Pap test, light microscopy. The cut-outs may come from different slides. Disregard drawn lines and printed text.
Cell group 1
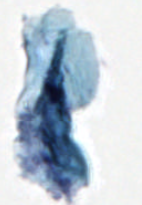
Seen here: superficial squamous cell(s) (category: normal cellular component).
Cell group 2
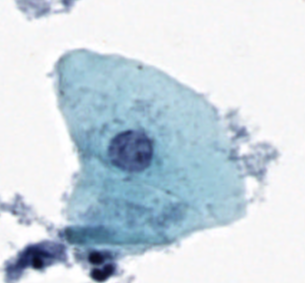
The finding here is intermediate squamous cell(s).
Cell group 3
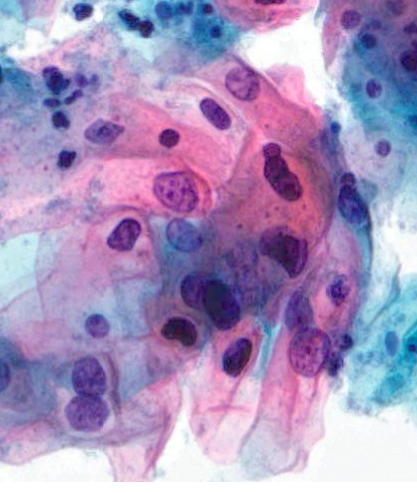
The finding here is low-grade squamous intraepithelial lesion (LSIL).
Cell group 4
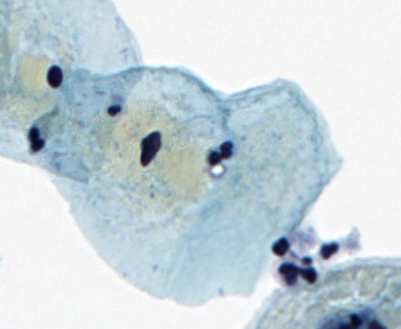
The finding here is intermediate squamous cell(s).
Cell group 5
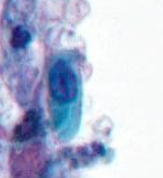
The finding here is squamous metaplasia.